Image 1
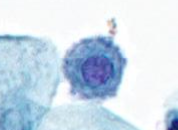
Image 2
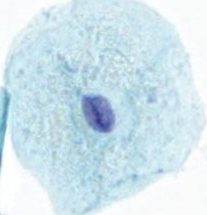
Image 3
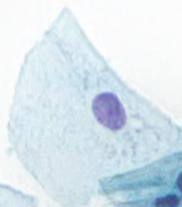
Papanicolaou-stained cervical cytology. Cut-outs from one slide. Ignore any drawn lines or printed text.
{"image_1": "Gardnerella vaginalis", "image_2": "intermediate squamous cell(s)", "image_3": "intermediate squamous cell(s)"}